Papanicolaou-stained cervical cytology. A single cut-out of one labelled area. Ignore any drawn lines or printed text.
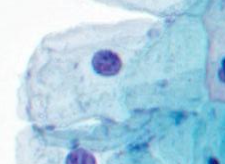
The finding here is intermediate squamous cell(s).